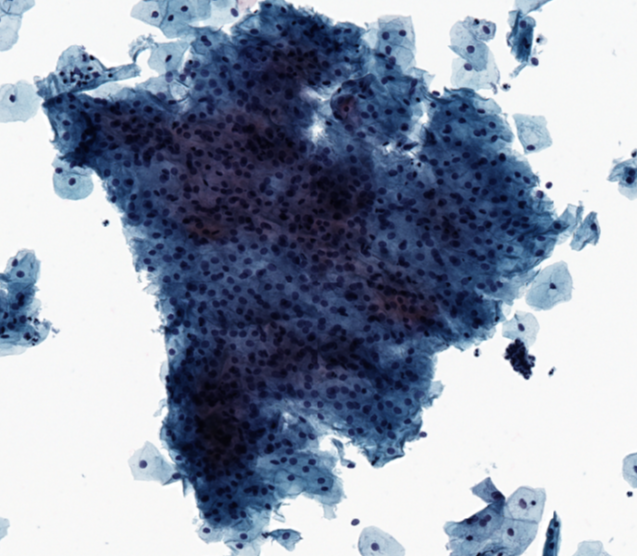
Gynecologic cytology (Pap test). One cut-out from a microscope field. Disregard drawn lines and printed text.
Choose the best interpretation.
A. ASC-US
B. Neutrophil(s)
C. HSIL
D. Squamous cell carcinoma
A. ASC-US